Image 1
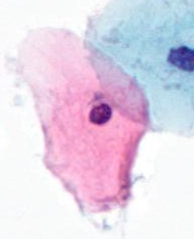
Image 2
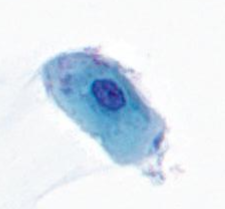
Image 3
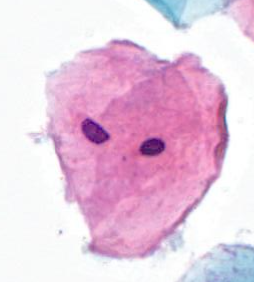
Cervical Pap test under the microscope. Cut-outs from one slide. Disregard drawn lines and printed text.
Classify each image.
Image 1: superficial squamous cell(s)
Image 2: atypical squamous cells of undetermined significance (ASC-US)
Image 3: superficial squamous cell(s)